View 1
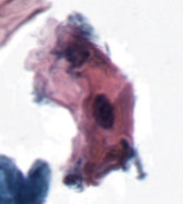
Gynecologic cytology (Pap test).
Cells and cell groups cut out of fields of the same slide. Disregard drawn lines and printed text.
Read as superficial squamous cell(s).
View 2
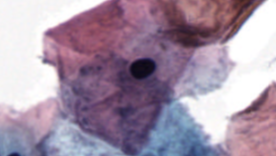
Interpretation: superficial squamous cell(s).